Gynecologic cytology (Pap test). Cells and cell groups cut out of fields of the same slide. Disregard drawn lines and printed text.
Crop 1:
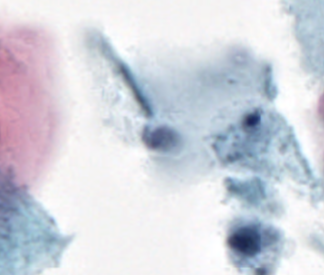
Interpretation: Trichomonas vaginalis.
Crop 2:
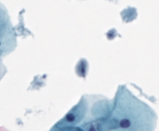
The finding here is Trichomonas vaginalis.
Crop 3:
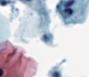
Trichomonas vaginalis. Category: organism.
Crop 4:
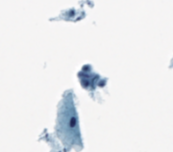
Trichomonas vaginalis.
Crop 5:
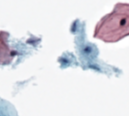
The finding here is Trichomonas vaginalis.
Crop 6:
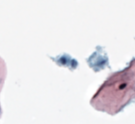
This shows Trichomonas vaginalis.
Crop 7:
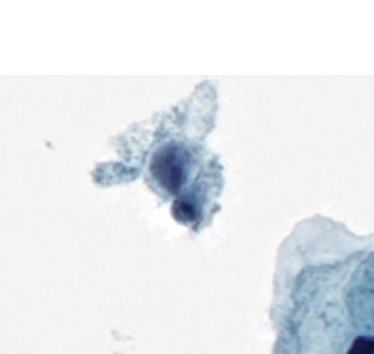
Trichomonas vaginalis. Category: organism.
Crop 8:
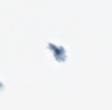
The finding here is Trichomonas vaginalis.